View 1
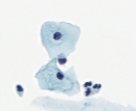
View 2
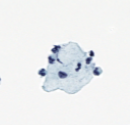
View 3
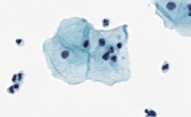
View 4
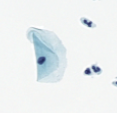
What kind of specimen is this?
Papanicolaou-stained cervical cytology.
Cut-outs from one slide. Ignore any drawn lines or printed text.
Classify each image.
View 1: intermediate squamous cell(s)
View 2: intermediate squamous cell(s)
View 3: intermediate squamous cell(s)
View 4: intermediate squamous cell(s)